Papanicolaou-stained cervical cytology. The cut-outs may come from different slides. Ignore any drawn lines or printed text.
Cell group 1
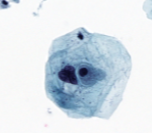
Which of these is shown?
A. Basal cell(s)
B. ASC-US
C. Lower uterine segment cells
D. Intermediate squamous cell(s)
D. Intermediate squamous cell(s)
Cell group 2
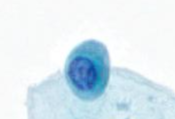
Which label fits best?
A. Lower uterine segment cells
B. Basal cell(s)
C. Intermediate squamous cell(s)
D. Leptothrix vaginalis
B. Basal cell(s)